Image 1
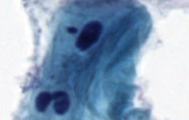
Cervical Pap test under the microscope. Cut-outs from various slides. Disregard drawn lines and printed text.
The finding here is intermediate squamous cell(s).
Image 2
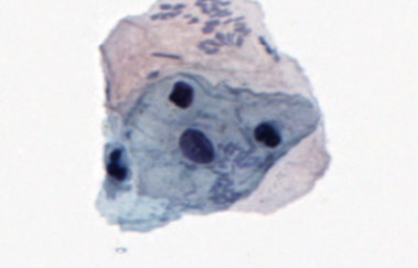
Seen here: intermediate squamous cell(s) (category: normal cellular component).